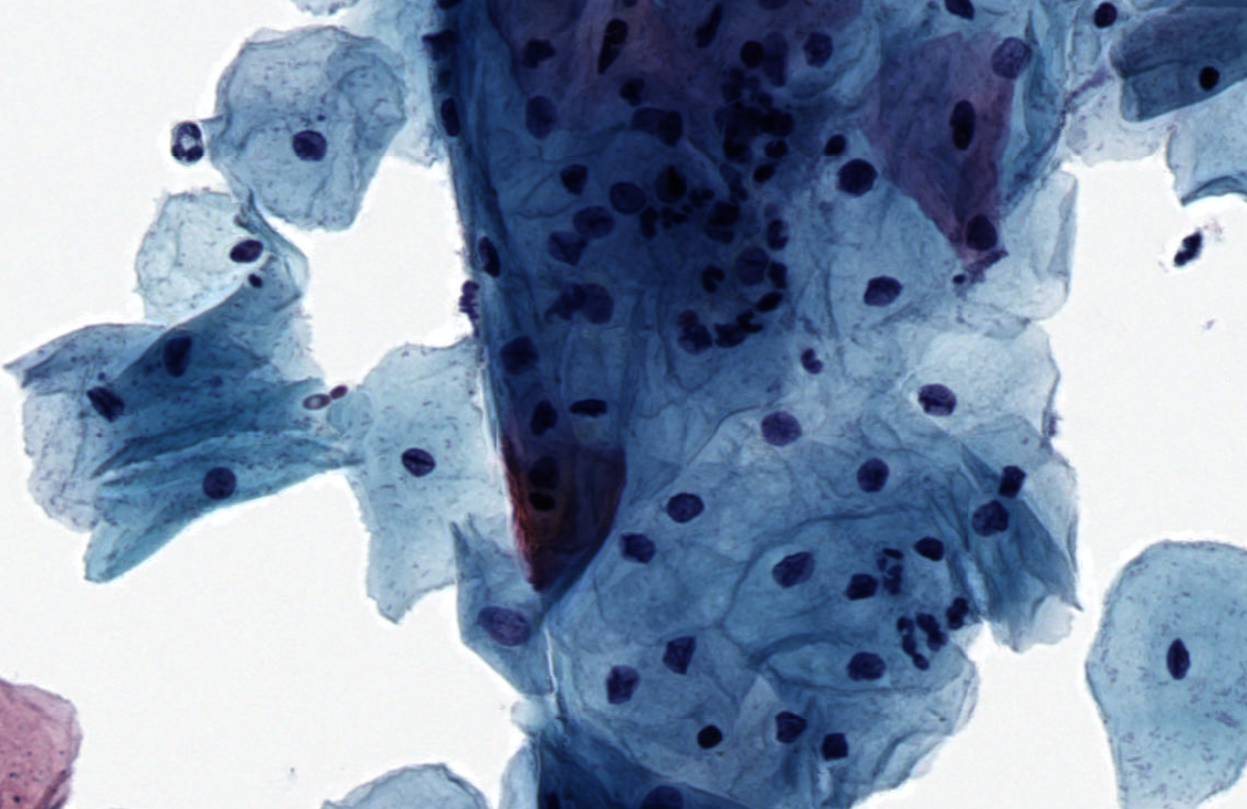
Papanicolaou-stained cervical cytology.
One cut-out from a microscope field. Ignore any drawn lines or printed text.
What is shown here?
Intermediate squamous cell(s). Category: normal cellular component.